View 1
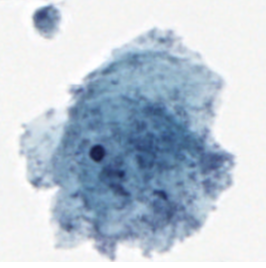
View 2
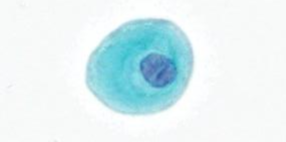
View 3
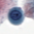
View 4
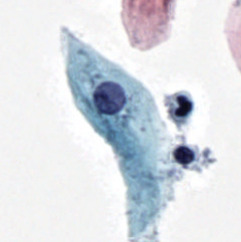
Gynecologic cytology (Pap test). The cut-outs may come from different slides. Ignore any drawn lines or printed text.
View 1: Gardnerella vaginalis
View 2: parabasal cell(s)
View 3: basal cell(s)
View 4: intermediate squamous cell(s)